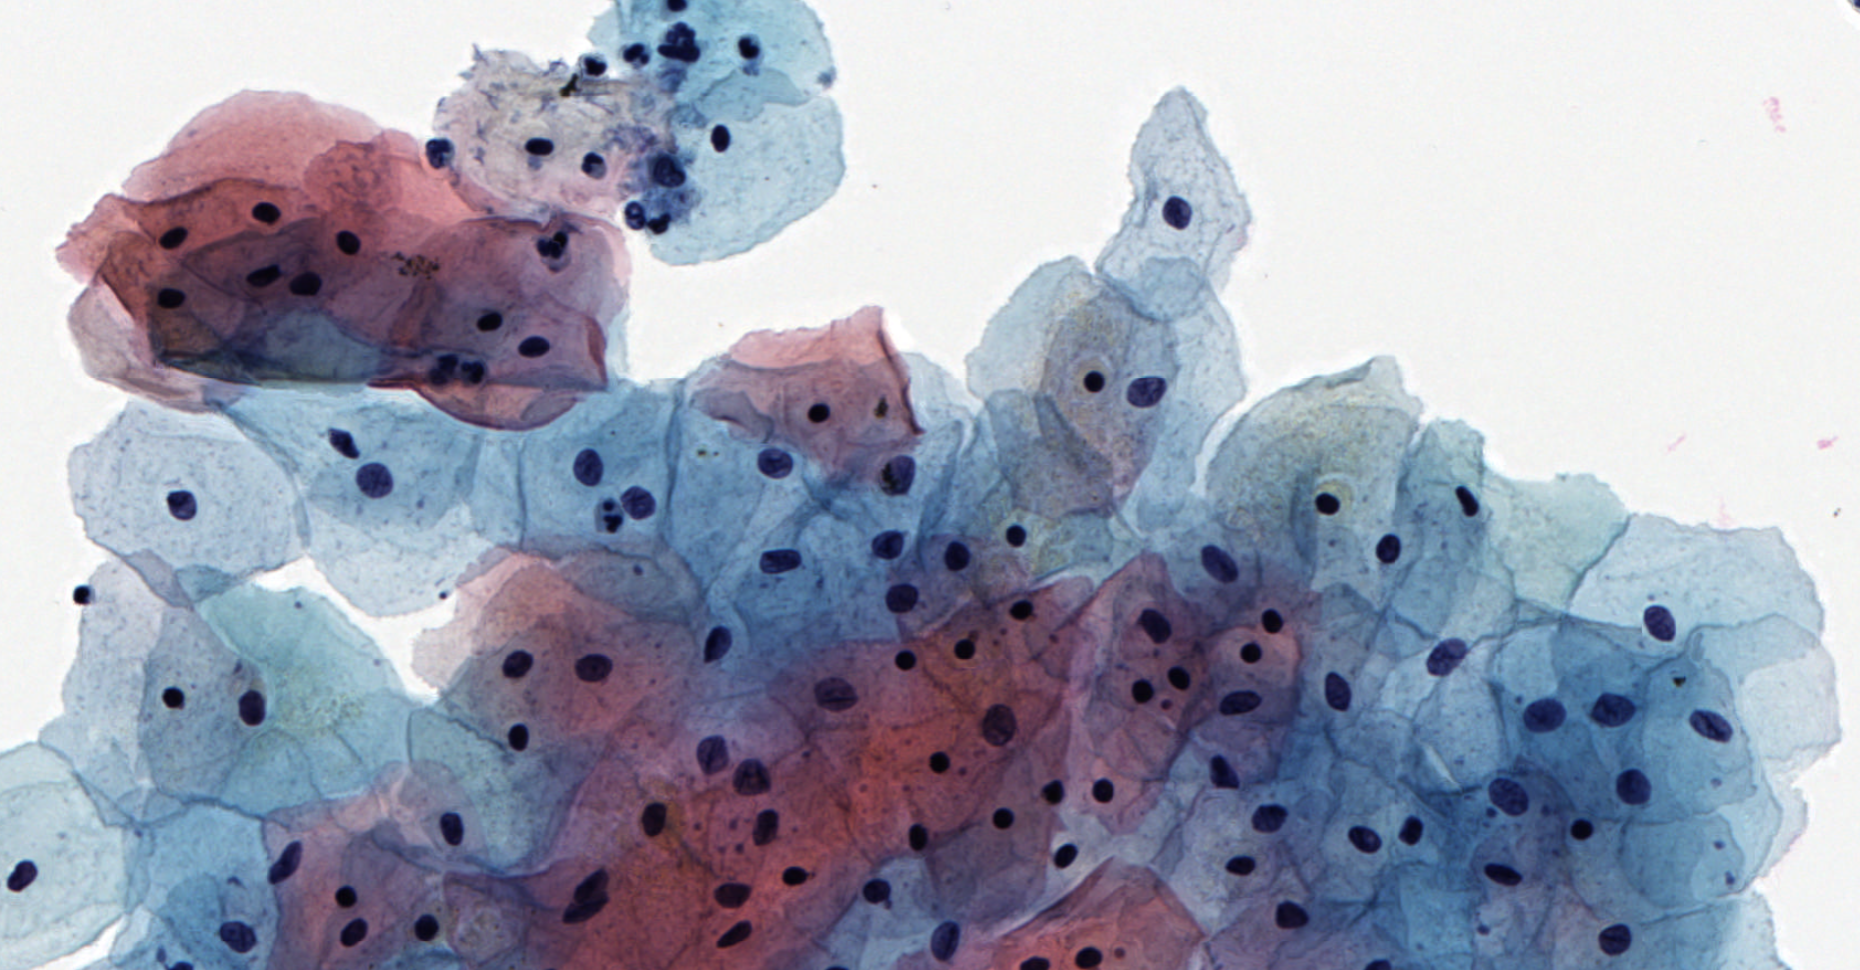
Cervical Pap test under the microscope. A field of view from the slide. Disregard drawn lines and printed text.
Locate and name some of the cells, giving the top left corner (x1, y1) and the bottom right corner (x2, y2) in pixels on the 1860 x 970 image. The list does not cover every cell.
1. Intermediate squamous cell(s): x1=11, y1=390, x2=356, y2=648
2. Superficial squamous cell(s): x1=614, y1=29, x2=872, y2=292
3. Intermediate squamous cell(s): x1=1053, y1=66, x2=1311, y2=351
4. Intermediate squamous cell(s): x1=1521, y1=477, x2=1827, y2=768